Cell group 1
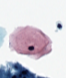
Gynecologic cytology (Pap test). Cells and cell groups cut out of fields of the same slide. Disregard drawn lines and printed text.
{"finding": "superficial squamous cell(s)", "category": "normal cellular component"}
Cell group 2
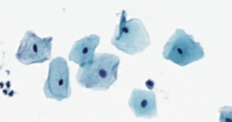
{"finding": "superficial squamous cell(s)", "category": "normal cellular component"}
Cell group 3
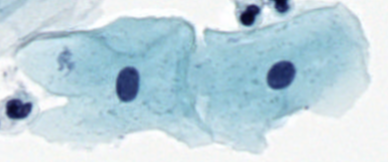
{"finding": "intermediate squamous cell(s)", "category": "normal cellular component"}